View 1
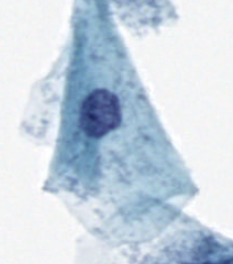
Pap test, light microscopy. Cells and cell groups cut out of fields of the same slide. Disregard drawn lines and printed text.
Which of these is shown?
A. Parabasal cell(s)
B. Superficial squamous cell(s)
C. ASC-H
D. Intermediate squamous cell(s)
D. Intermediate squamous cell(s)
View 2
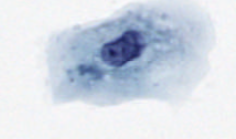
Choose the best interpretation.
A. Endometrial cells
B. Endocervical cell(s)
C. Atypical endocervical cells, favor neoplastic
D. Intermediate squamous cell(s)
D. Intermediate squamous cell(s)